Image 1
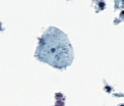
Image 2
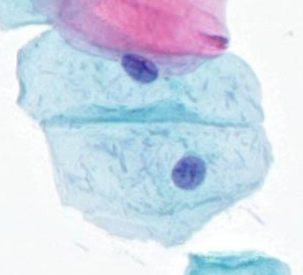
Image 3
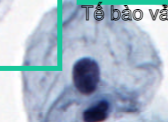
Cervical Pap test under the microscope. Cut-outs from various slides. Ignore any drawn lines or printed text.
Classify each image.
Image 1: intermediate squamous cell(s)
Image 2: intermediate squamous cell(s)
Image 3: intermediate squamous cell(s)